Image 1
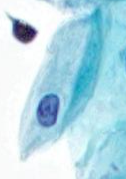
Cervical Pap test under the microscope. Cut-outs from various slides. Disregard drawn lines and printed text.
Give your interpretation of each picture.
Interpretation: ASC-US.
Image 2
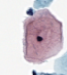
Superficial squamous cell(s). Category: normal cellular component.
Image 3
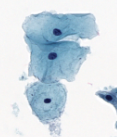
Interpretation: intermediate squamous cell(s).